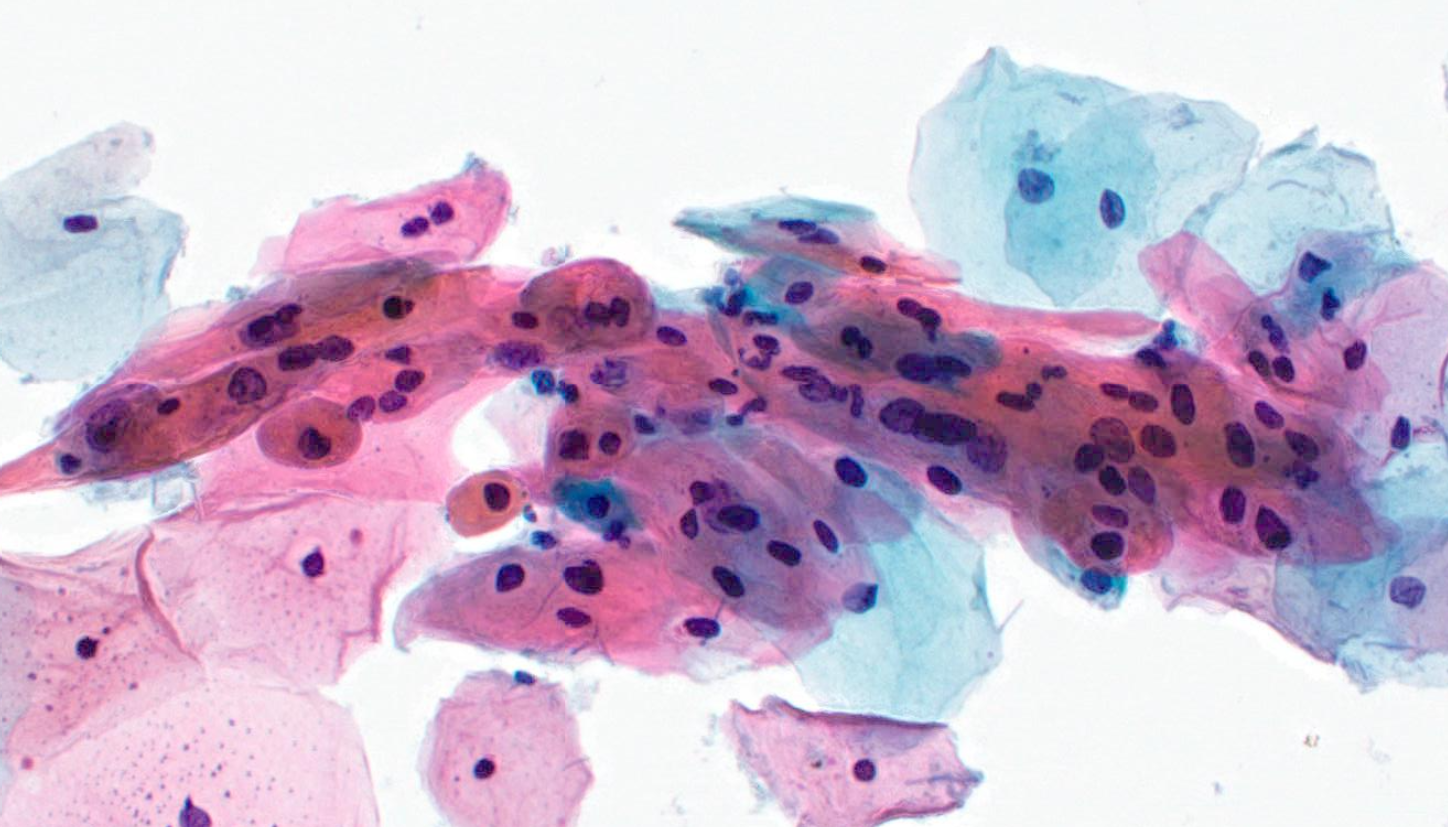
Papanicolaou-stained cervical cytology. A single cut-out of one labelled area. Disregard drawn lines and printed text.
The finding here is atypical squamous cells of undetermined significance (ASC-US).